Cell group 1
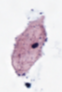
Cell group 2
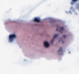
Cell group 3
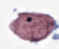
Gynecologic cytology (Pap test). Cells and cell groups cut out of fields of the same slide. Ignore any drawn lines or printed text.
Cell group 1: superficial squamous cell(s)
Cell group 2: superficial squamous cell(s)
Cell group 3: superficial squamous cell(s)